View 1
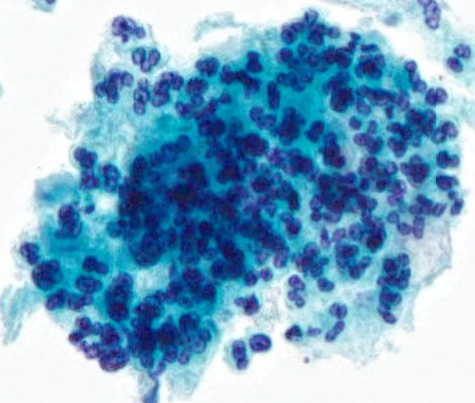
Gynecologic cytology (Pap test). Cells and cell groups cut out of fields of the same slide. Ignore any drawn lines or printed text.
Finding: neutrophil(s)
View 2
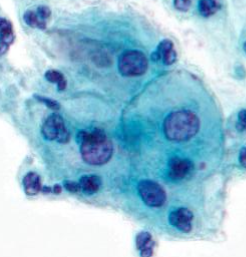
Finding: intermediate squamous cell(s)
Category: normal cellular component